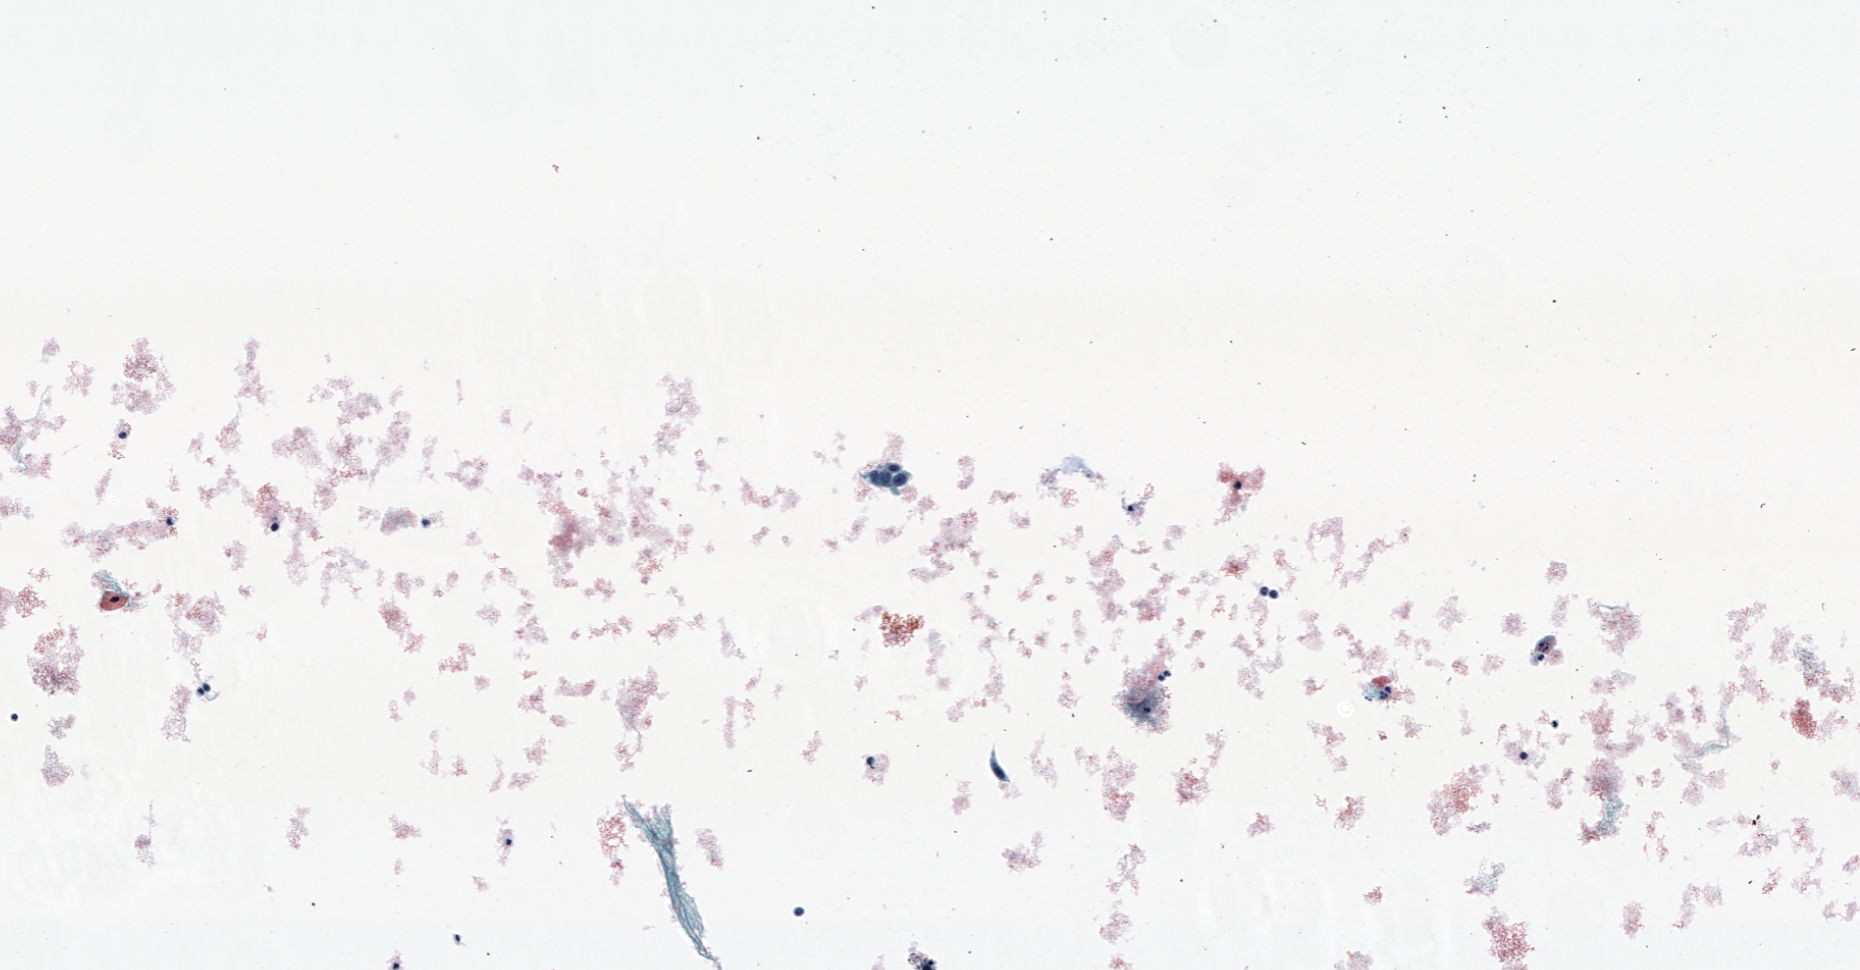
Papanicolaou-stained cervical cytology.
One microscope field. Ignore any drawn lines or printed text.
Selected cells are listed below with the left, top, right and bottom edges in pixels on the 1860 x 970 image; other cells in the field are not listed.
Keratotic change at left=83, top=572, right=157, bottom=643
Polymorphonuclear neutrophil(s) at left=104, top=416, right=145, bottom=457
Polymorphonuclear neutrophil(s) at left=243, top=501, right=302, bottom=544
Polymorphonuclear neutrophil(s) at left=759, top=862, right=846, bottom=942
Atypical squamous cells, cannot exclude HSIL (ASC-H) at left=968, top=719, right=1045, bottom=828
Polymorphonuclear neutrophil(s) at left=1243, top=565, right=1314, bottom=625
Polymorphonuclear neutrophil(s) at left=1496, top=732, right=1547, bottom=780